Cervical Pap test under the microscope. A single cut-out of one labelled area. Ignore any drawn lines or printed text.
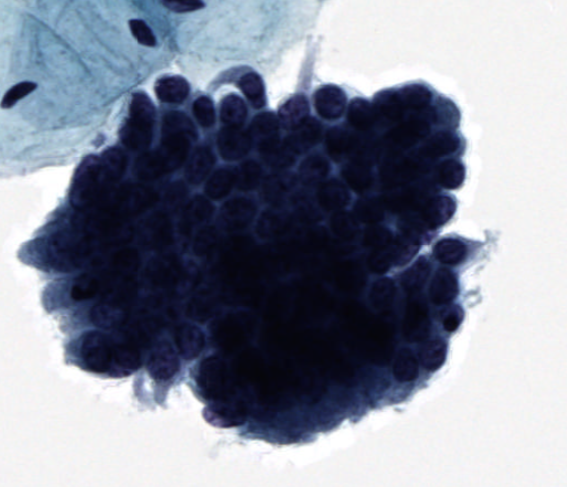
The finding here is endocervical cell(s).